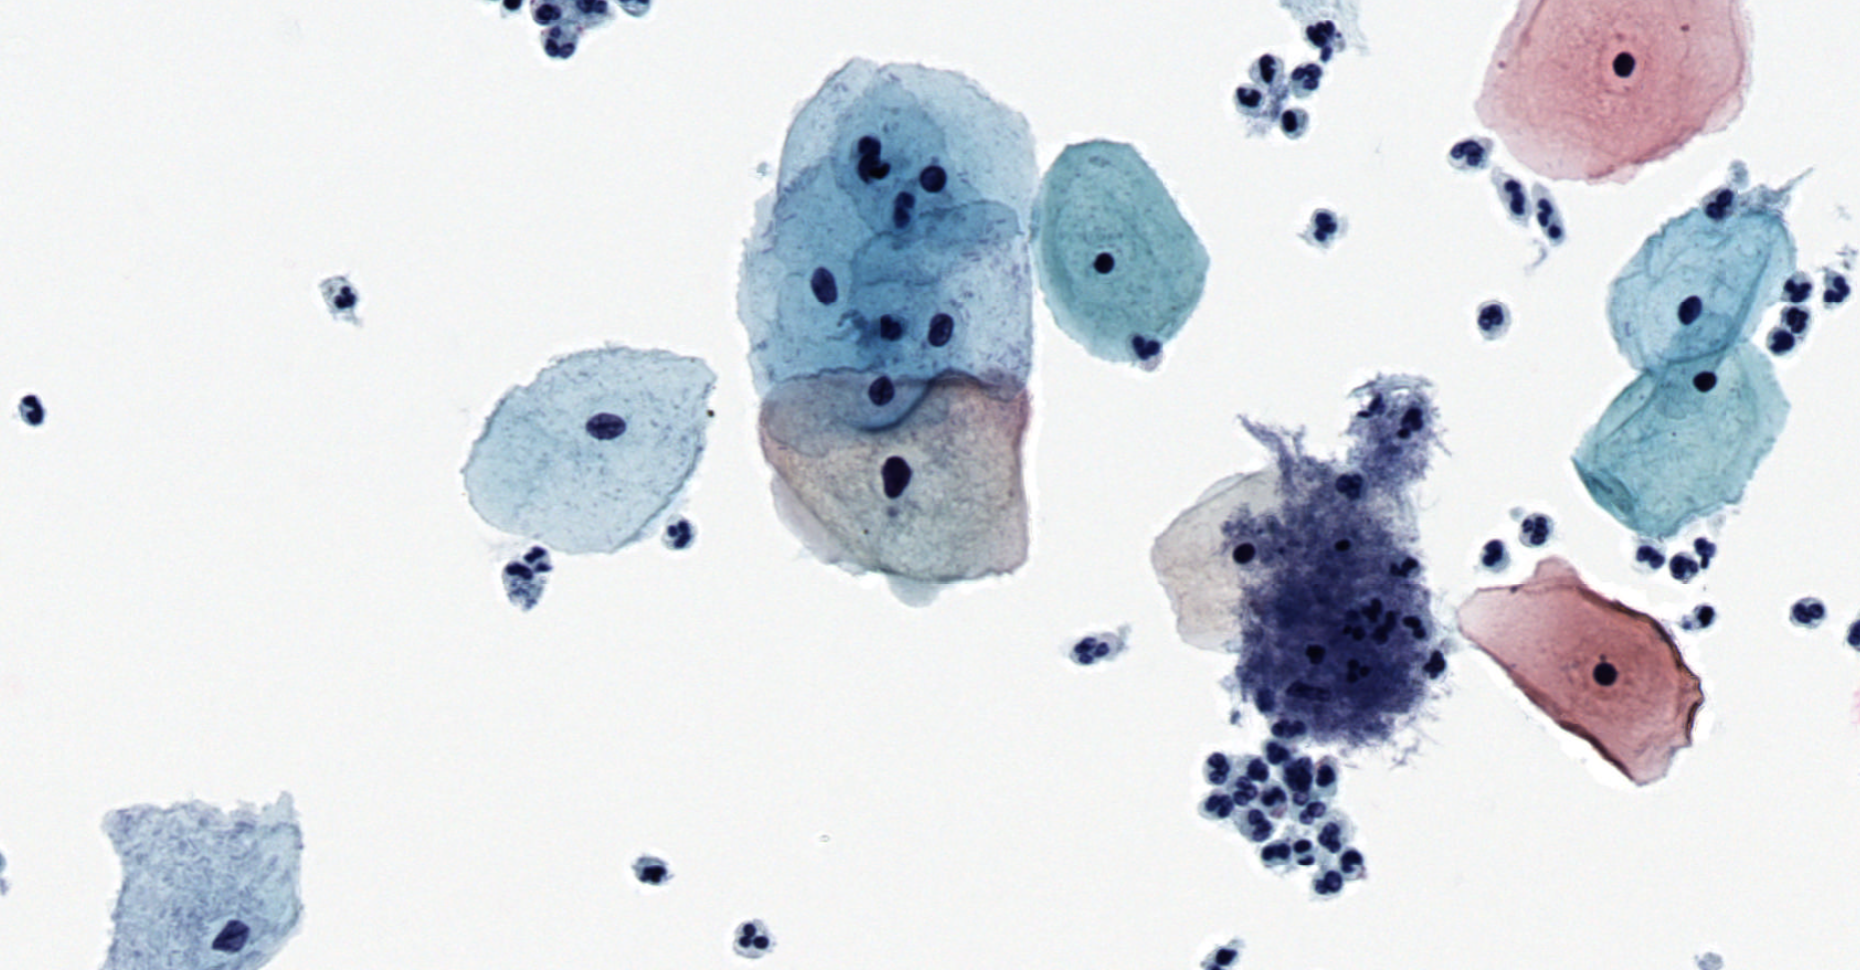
Cervical Pap test under the microscope.
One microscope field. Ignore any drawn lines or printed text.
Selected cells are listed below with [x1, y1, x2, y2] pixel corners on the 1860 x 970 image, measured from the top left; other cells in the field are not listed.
- [411, 300, 743, 635]: intermediate squamous cell(s)
- [723, 348, 1038, 639]: intermediate squamous cell(s)
- [1003, 123, 1209, 379]: superficial squamous cell(s)
- [1379, 543, 1755, 853]: superficial squamous cell(s)
- [1556, 206, 1860, 549]: superficial squamous cell(s)